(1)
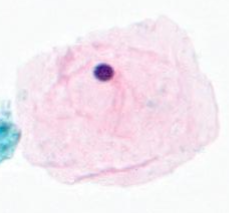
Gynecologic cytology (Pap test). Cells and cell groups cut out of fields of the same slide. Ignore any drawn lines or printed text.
Superficial squamous cell(s). Category: normal cellular component.
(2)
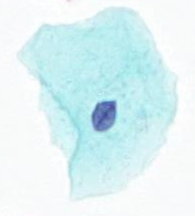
The finding here is intermediate squamous cell(s).
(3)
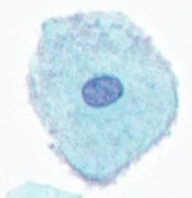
Intermediate squamous cell(s).
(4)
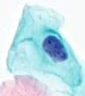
Low-grade squamous intraepithelial lesion (LSIL).
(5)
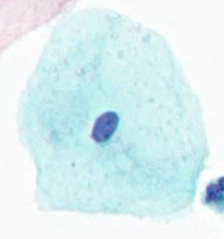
Interpretation: intermediate squamous cell(s).
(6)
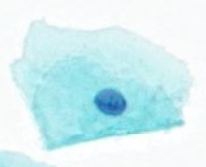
Seen here: intermediate squamous cell(s) (category: normal cellular component).